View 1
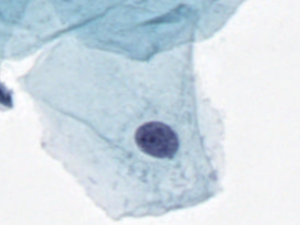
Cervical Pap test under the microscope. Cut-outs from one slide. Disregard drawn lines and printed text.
{"finding": "intermediate squamous cell(s)", "category": "normal cellular component"}
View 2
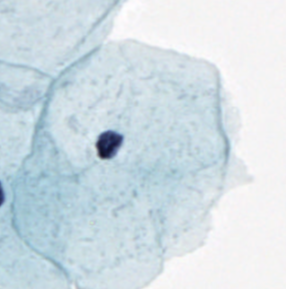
{"finding": "superficial squamous cell(s)", "category": "normal cellular component"}
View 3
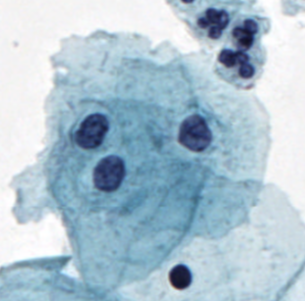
{"finding": "intermediate squamous cell(s)", "category": "normal cellular component"}
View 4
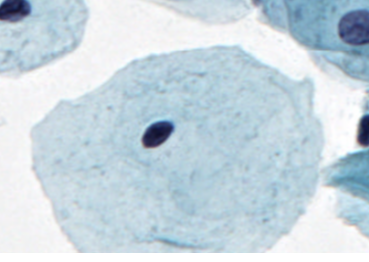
{"finding": "superficial squamous cell(s)", "category": "normal cellular component"}